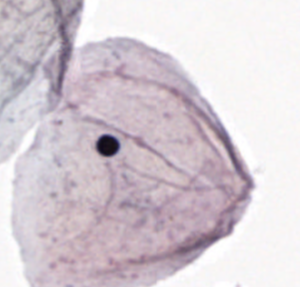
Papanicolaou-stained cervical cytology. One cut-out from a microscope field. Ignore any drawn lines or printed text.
Superficial squamous cell(s). Category: normal cellular component.